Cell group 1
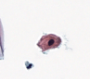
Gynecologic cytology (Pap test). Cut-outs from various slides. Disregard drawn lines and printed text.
Finding: keratotic change
Category: non-neoplastic finding
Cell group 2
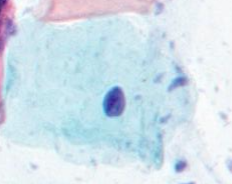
Finding: intermediate squamous cell(s)
Category: normal cellular component
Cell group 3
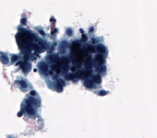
Finding: squamous cell carcinoma (SCC)
Category: epithelial cell abnormality, squamous
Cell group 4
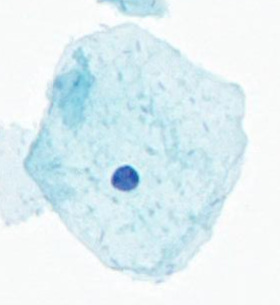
Finding: superficial squamous cell(s)
Category: normal cellular component